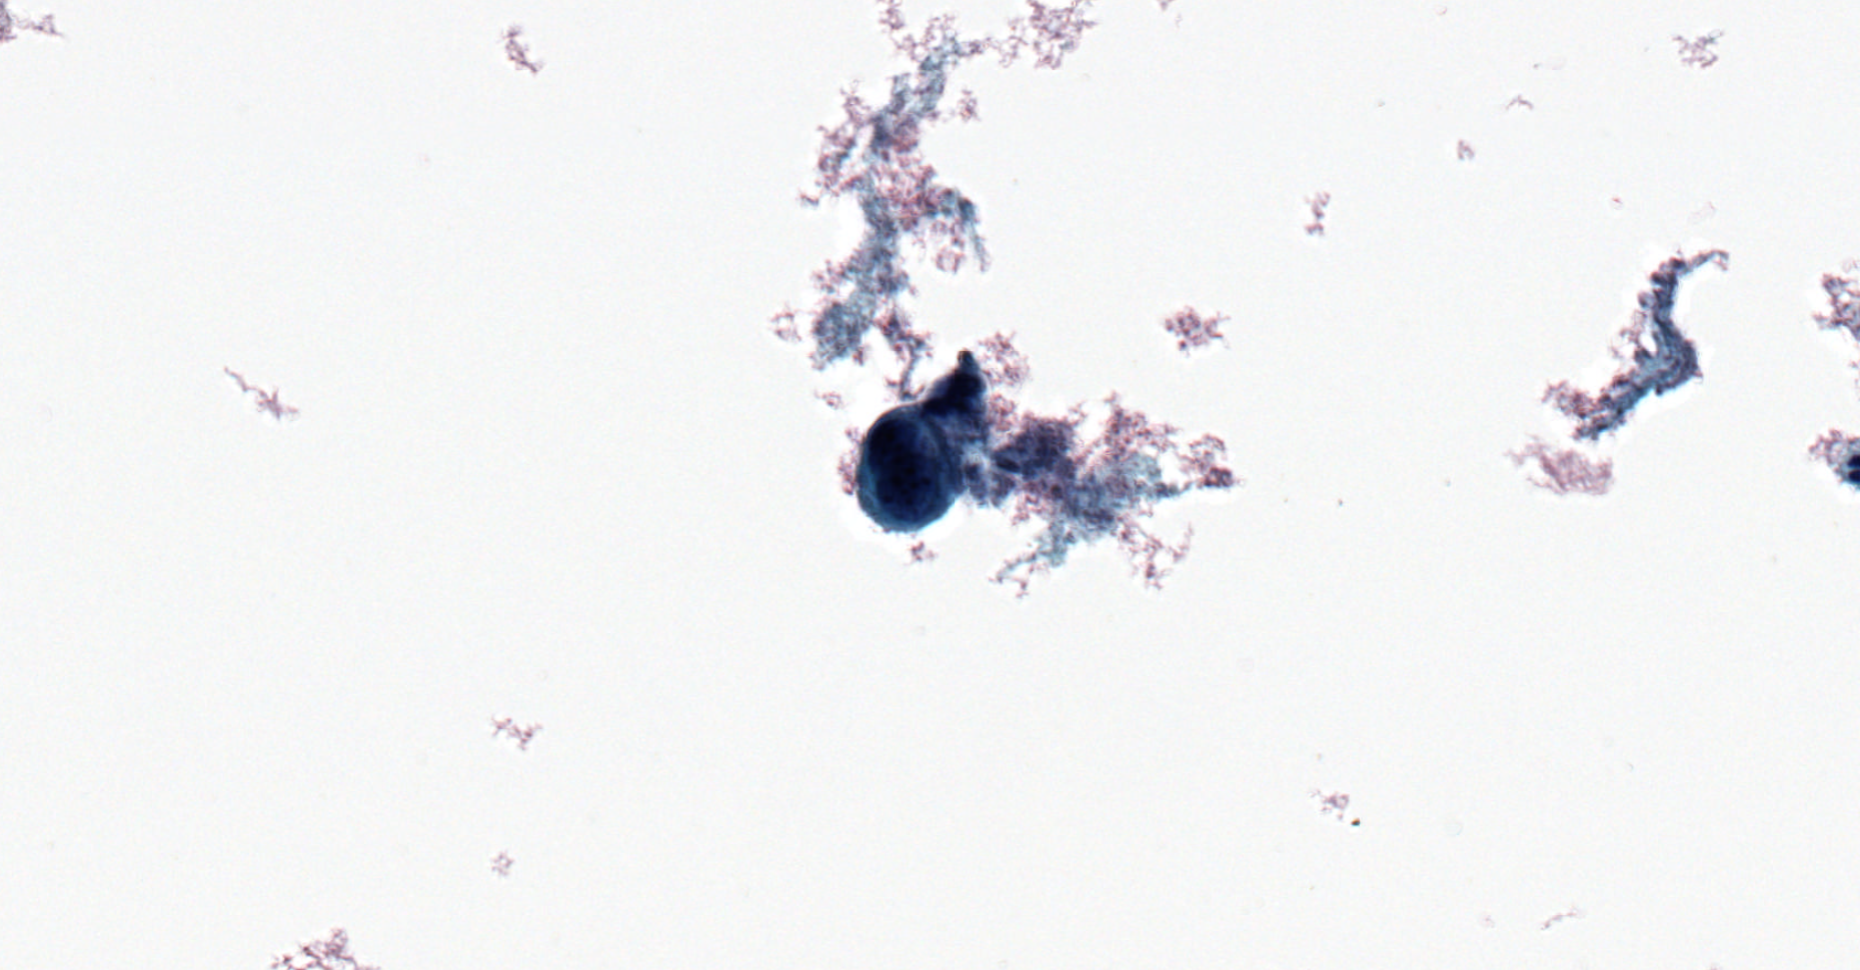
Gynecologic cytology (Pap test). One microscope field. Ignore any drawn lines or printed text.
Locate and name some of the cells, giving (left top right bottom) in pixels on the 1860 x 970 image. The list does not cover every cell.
1. Endocervical adenocarcinoma: (747 289 1121 587)